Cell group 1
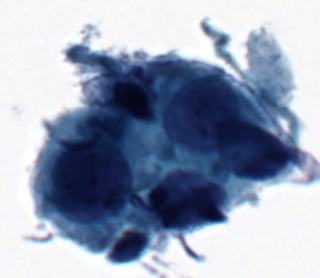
Gynecologic cytology (Pap test).
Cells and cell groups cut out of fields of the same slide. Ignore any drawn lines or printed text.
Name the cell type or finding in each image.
HSIL.
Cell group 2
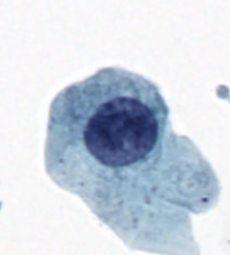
Interpretation: LSIL.
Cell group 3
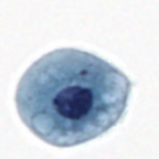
Read as histiocyte(s).
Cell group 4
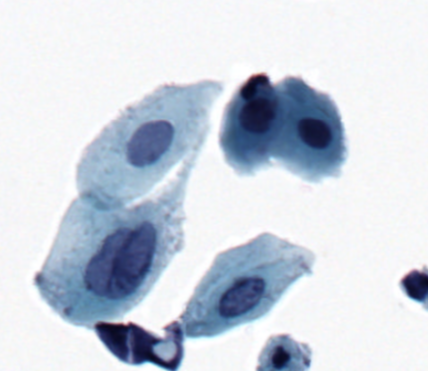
Seen here: ASC-H (category: epithelial cell abnormality, squamous).
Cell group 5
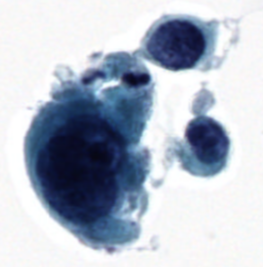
Interpretation: HSIL.
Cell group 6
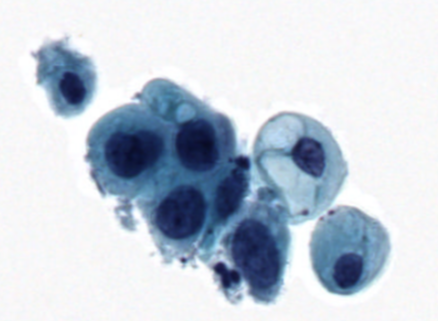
Read as ASC-H.